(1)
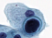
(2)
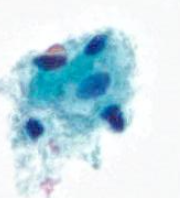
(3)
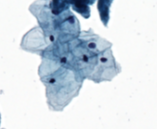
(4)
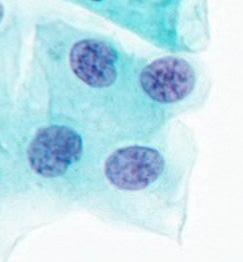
Gynecologic cytology (Pap test).
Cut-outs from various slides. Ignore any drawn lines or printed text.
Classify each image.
Image 1: low-grade squamous intraepithelial lesion (LSIL)
Image 2: squamous metaplasia
Image 3: superficial squamous cell(s)
Image 4: low-grade squamous intraepithelial lesion (LSIL)